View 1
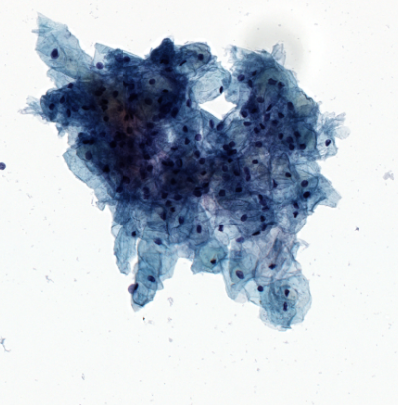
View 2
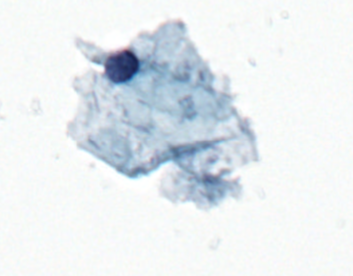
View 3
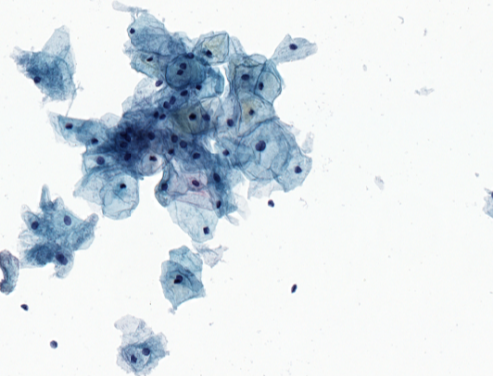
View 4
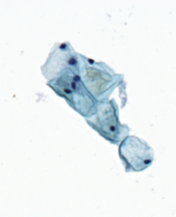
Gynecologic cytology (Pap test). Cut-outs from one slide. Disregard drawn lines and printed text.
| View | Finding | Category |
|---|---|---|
| 1 | superficial squamous cell(s) | normal cellular component |
| 2 | Gardnerella vaginalis | organism |
| 3 | Gardnerella vaginalis | organism |
| 4 | superficial squamous cell(s) | normal cellular component |